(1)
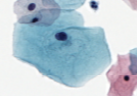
Papanicolaou-stained cervical cytology.
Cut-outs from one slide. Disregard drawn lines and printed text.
The finding here is intermediate squamous cell(s).
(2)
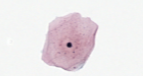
This shows superficial squamous cell(s).
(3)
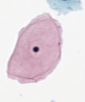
Read as superficial squamous cell(s).
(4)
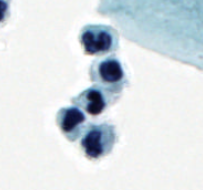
This shows neutrophil(s).
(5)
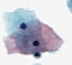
Interpretation: intermediate squamous cell(s).
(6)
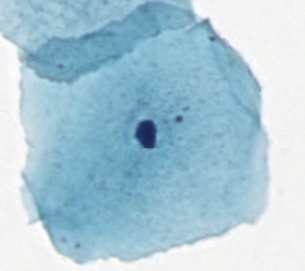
The finding here is superficial squamous cell(s).
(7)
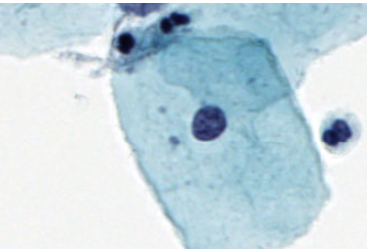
Seen here: intermediate squamous cell(s) (category: normal cellular component).
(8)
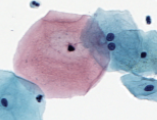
Read as superficial squamous cell(s).